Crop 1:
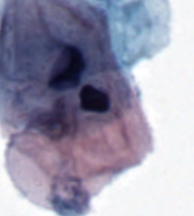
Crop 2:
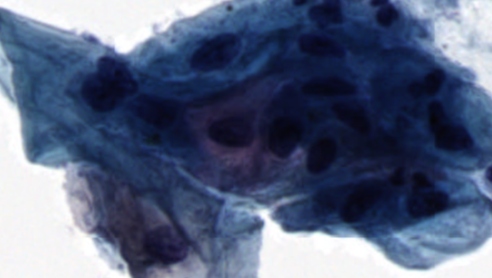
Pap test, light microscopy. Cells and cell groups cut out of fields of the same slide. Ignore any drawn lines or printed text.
{"crop_1": "superficial squamous cell(s)", "crop_2": "intermediate squamous cell(s)"}